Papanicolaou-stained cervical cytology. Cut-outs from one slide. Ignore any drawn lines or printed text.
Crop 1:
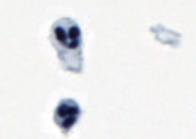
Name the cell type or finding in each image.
Read as neutrophil(s).
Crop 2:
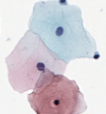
Seen here: superficial squamous cell(s) (category: normal cellular component).
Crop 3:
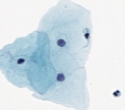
This shows superficial squamous cell(s).
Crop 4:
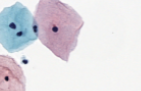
Superficial squamous cell(s). Category: normal cellular component.
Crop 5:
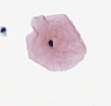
Superficial squamous cell(s).